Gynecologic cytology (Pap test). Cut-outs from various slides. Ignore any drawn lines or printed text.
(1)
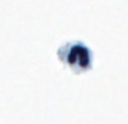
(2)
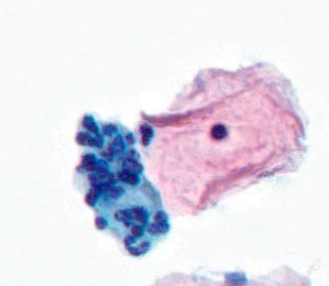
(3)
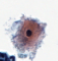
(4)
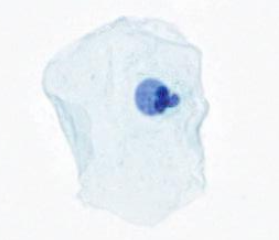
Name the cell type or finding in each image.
Image 1: neutrophil(s)
Image 2: superficial squamous cell(s)
Image 3: Gardnerella vaginalis (shift in flora suggestive of bacterial vaginosis)
Image 4: intermediate squamous cell(s)